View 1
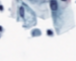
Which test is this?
Gynecologic cytology (Pap test).
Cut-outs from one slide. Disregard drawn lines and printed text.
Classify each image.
Trichomonas vaginalis. Category: organism.
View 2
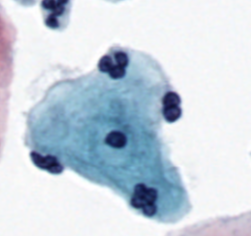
This shows superficial squamous cell(s).
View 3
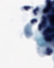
The finding here is Trichomonas vaginalis.
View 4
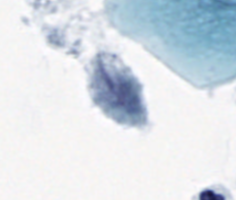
Read as Trichomonas vaginalis.